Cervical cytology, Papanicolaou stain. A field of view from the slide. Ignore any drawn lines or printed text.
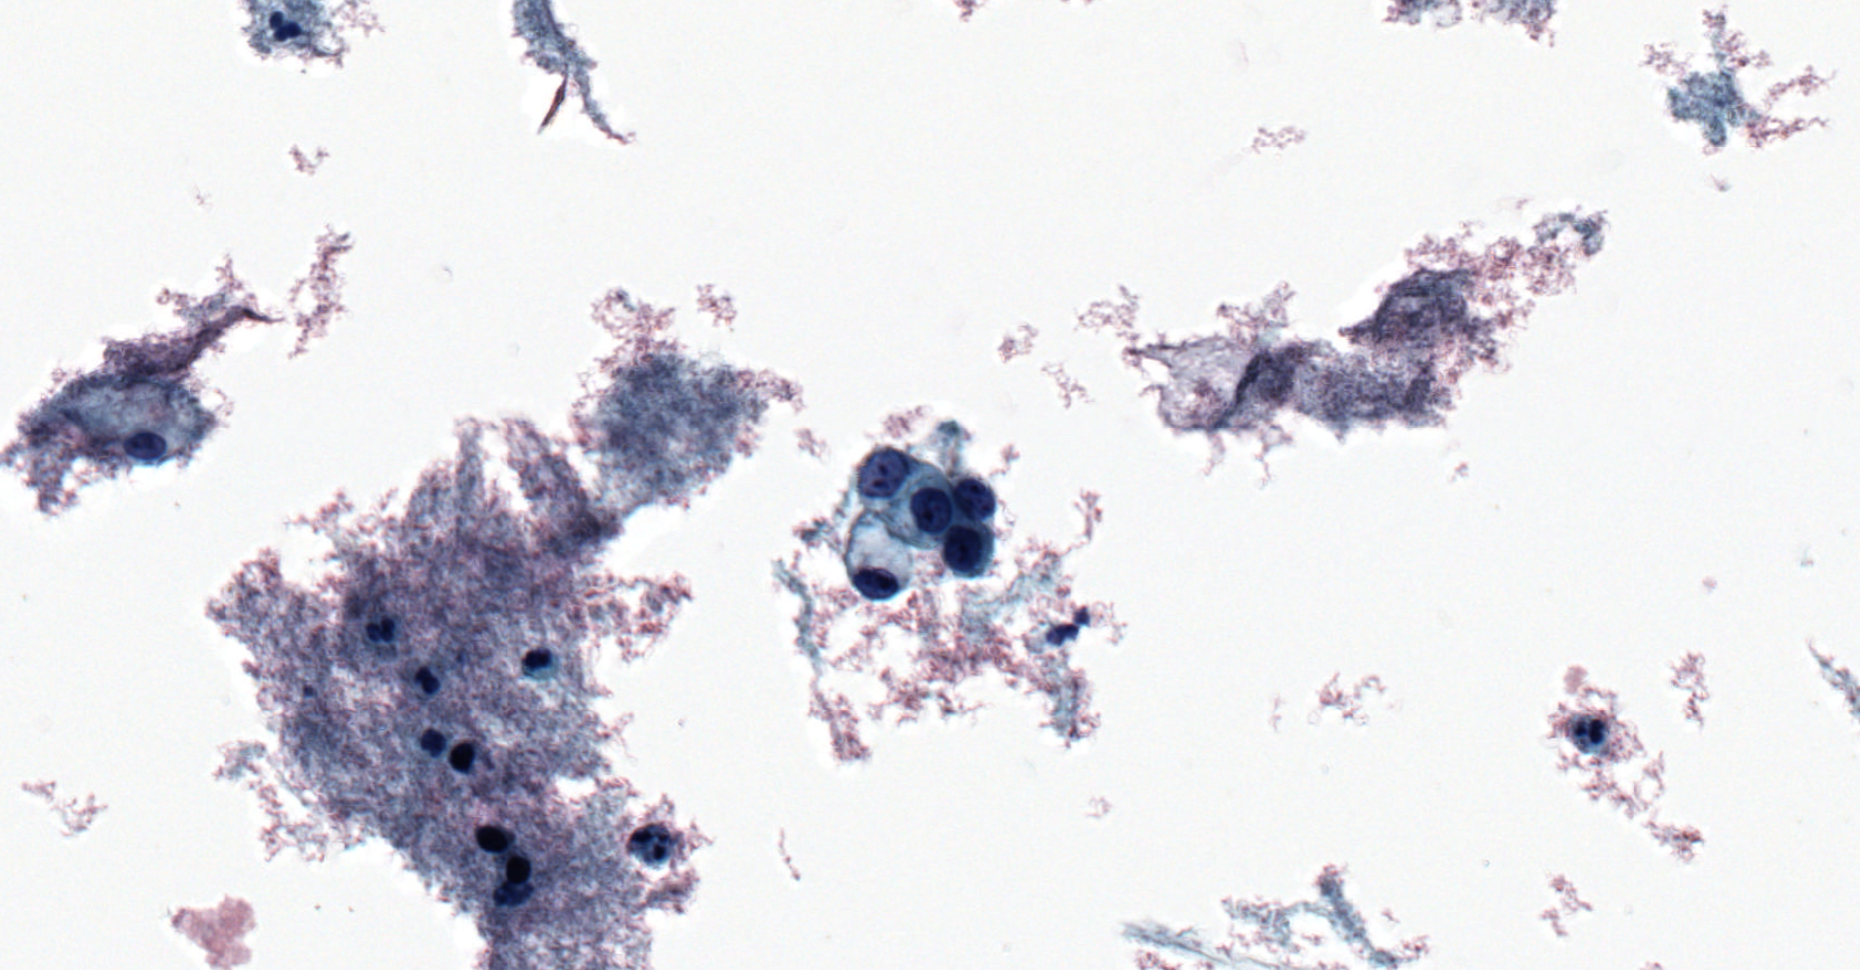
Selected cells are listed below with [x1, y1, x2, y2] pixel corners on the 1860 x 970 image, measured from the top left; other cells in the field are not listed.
1. Intermediate squamous cell(s): [52, 324, 282, 515]